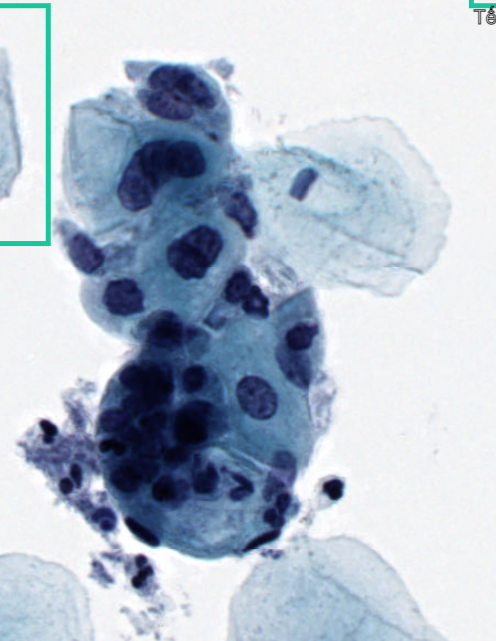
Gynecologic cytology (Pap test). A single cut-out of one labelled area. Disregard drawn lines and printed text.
LSIL. Category: epithelial cell abnormality, squamous.